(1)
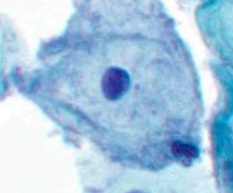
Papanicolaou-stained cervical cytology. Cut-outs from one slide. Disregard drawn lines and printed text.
Gardnerella vaginalis (shift in flora suggestive of bacterial vaginosis). Category: organism.
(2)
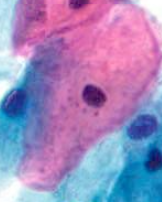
This shows superficial squamous cell(s).
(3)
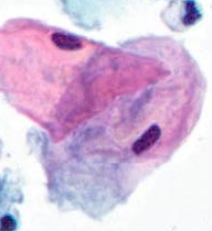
Superficial squamous cell(s).
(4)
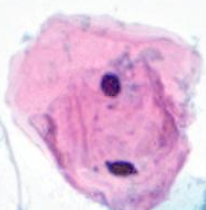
Superficial squamous cell(s).